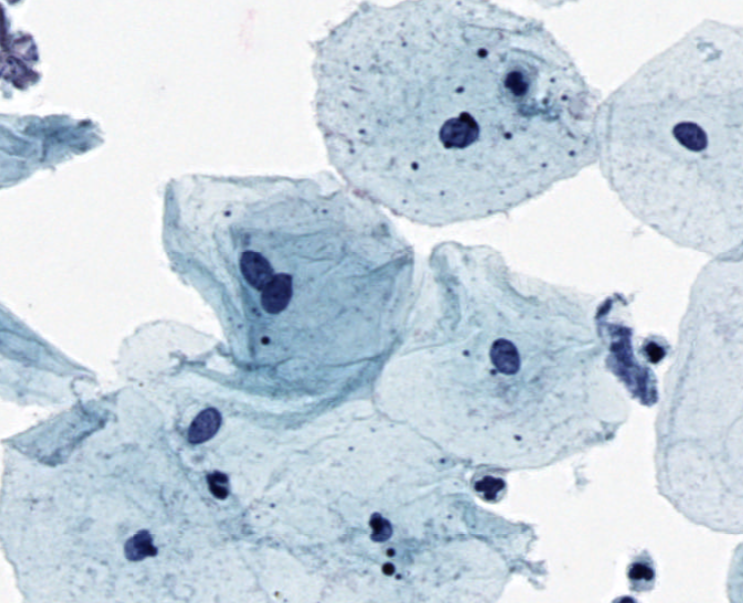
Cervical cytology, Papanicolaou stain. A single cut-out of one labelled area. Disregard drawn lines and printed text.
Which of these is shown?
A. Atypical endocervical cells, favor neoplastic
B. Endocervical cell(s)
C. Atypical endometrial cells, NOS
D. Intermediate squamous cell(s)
D. Intermediate squamous cell(s)